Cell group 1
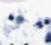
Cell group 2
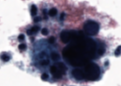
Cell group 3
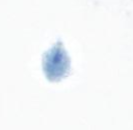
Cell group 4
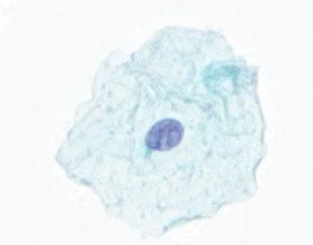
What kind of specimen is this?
Cervical Pap test under the microscope.
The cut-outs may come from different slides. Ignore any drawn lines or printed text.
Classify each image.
Cell group 1: Trichomonas vaginalis
Cell group 2: HSV-infected cell(s)
Cell group 3: Trichomonas vaginalis
Cell group 4: intermediate squamous cell(s)